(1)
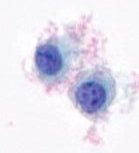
Pap test, light microscopy.
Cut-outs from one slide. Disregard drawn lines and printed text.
{"finding": "HSIL", "category": "epithelial cell abnormality, squamous"}
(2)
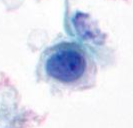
{"finding": "HSIL", "category": "epithelial cell abnormality, squamous"}
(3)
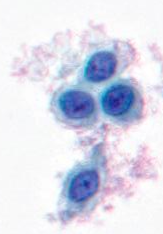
{"finding": "HSIL", "category": "epithelial cell abnormality, squamous"}